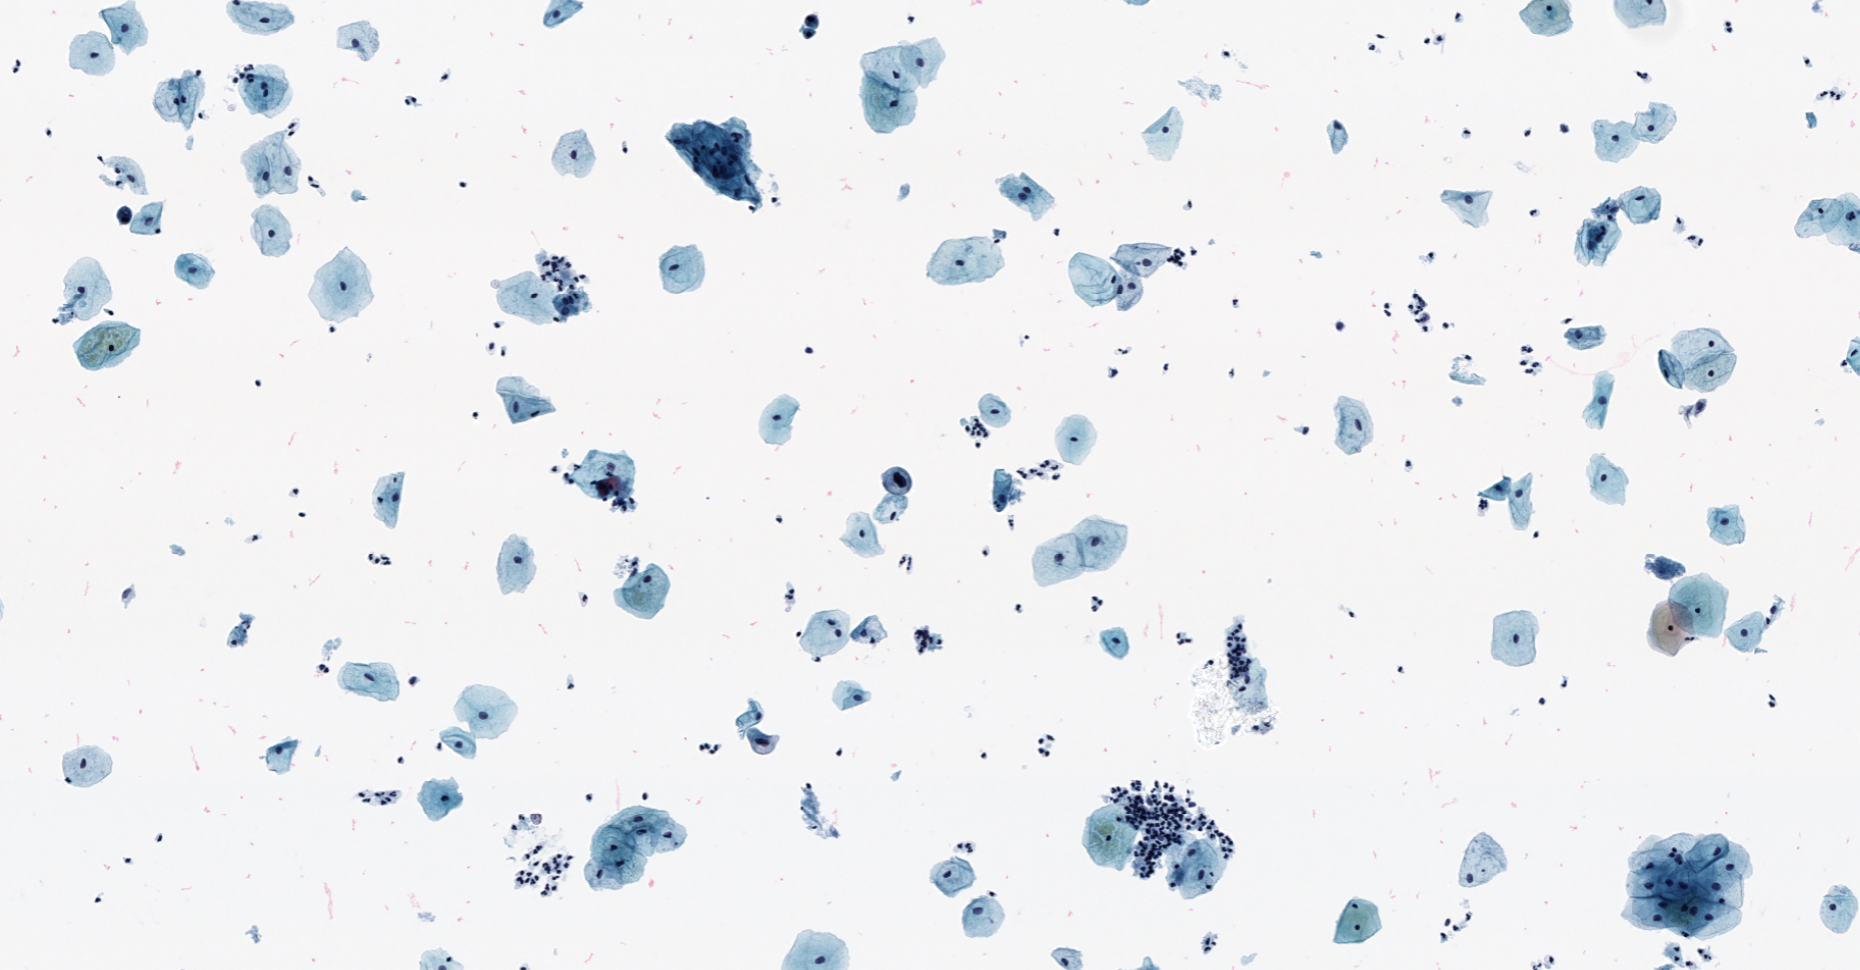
Papanicolaou-stained cervical cytology.
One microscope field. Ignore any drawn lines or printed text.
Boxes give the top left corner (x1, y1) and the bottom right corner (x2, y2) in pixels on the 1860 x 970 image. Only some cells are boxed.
1. HSIL: x1=848, y1=436, x2=970, y2=541